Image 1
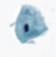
Pap test, light microscopy.
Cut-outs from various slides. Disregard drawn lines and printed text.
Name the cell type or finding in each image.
This shows intermediate squamous cell(s).
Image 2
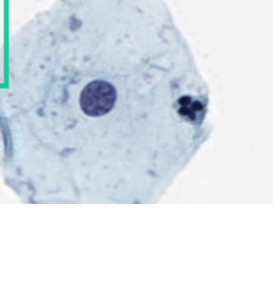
This shows intermediate squamous cell(s).